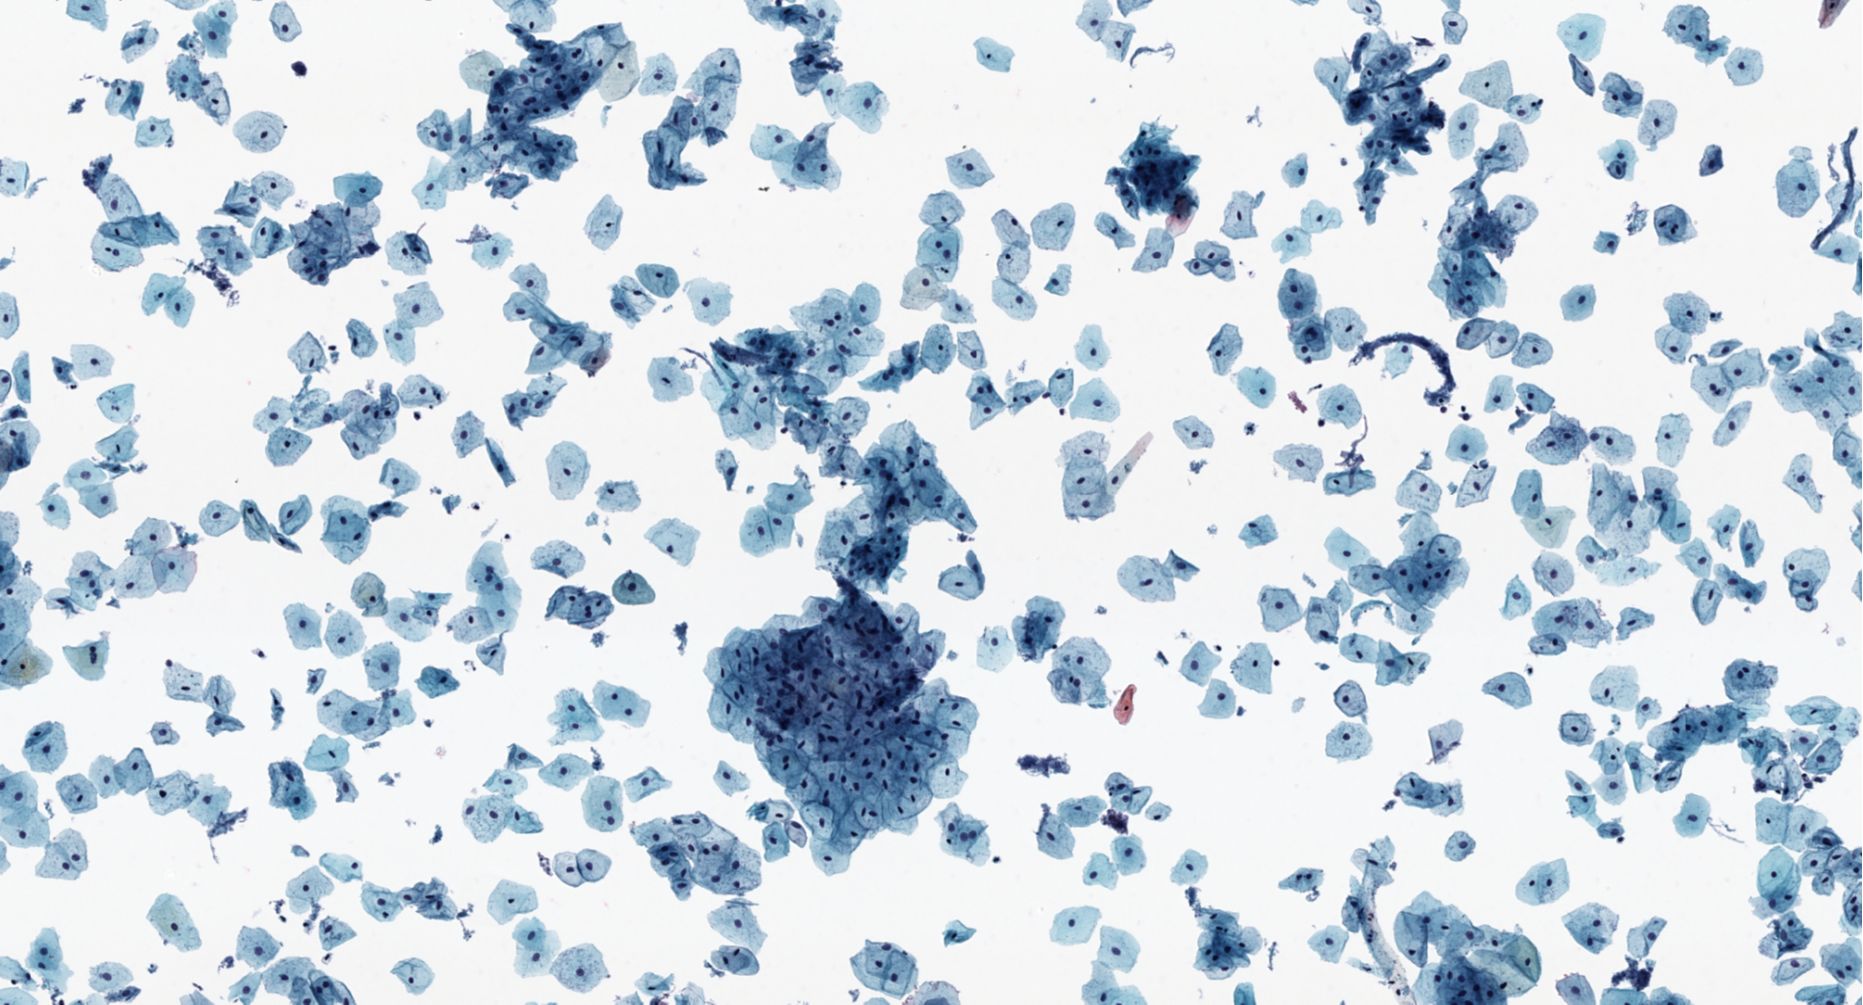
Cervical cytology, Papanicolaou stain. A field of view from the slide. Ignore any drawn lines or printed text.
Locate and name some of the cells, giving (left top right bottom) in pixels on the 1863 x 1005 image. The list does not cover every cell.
- (1106 676 1150 736): superficial squamous cell(s)